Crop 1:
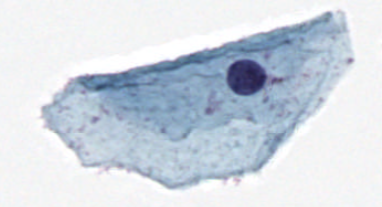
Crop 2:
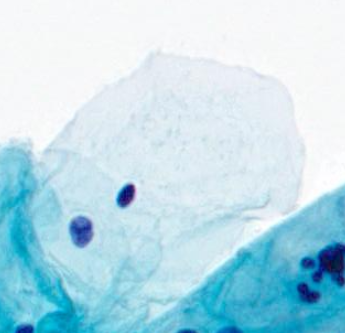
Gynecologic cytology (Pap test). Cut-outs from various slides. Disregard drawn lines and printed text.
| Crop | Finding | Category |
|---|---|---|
| 1 | intermediate squamous cell(s) | normal cellular component |
| 2 | superficial squamous cell(s) | normal cellular component |